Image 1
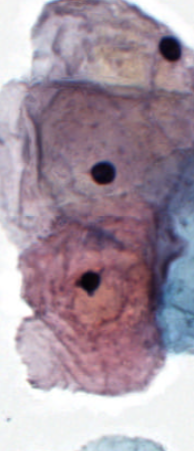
Pap test, light microscopy.
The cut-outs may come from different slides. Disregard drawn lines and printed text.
This shows superficial squamous cell(s).
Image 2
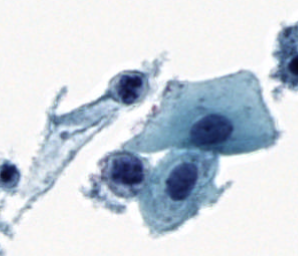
Interpretation: parabasal cell(s).
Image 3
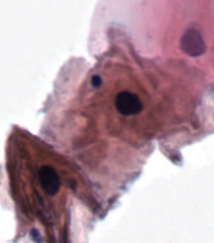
Interpretation: superficial squamous cell(s).
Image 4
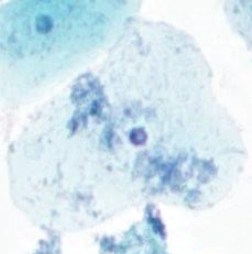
The finding here is superficial squamous cell(s).